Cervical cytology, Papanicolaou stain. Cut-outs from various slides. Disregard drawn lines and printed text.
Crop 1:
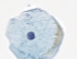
Finding: intermediate squamous cell(s)
Category: normal cellular component
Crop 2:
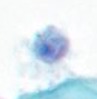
Finding: Trichomonas vaginalis
Category: organism
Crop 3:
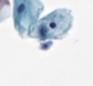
Finding: Trichomonas vaginalis
Category: organism